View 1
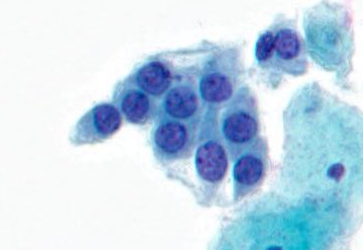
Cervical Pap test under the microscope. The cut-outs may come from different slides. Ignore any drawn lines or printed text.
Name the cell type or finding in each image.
Endocervical glandular cell(s).
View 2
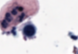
The finding here is ASC-H.
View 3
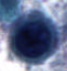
Basal cell(s). Category: normal cellular component.
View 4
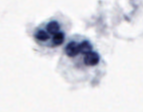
Read as neutrophil(s).
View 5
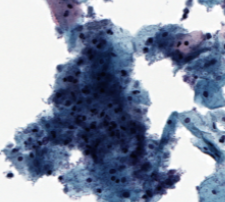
This shows Gardnerella vaginalis.
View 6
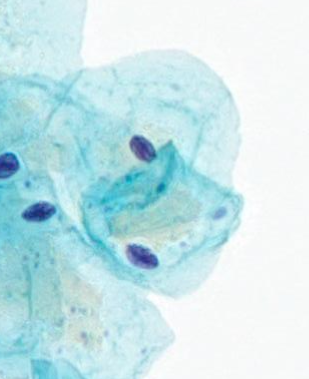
The finding here is intermediate squamous cell(s).